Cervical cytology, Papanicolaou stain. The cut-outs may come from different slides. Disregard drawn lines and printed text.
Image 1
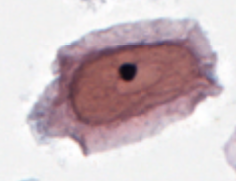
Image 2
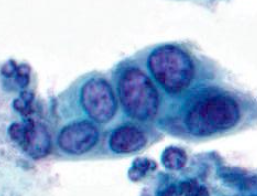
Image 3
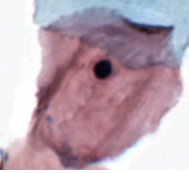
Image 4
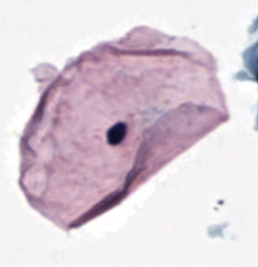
Image 1: superficial squamous cell(s)
Image 2: HSIL
Image 3: superficial squamous cell(s)
Image 4: superficial squamous cell(s)